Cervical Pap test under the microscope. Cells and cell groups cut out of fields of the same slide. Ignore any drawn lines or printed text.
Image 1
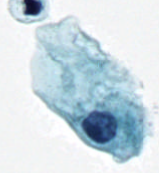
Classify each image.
Read as intermediate squamous cell(s).
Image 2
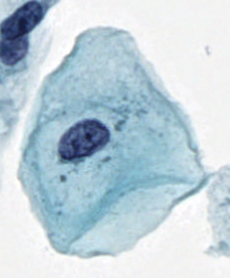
Intermediate squamous cell(s). Category: normal cellular component.
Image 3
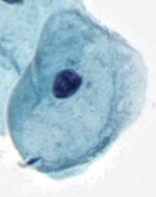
Interpretation: intermediate squamous cell(s).